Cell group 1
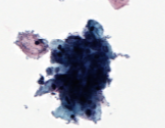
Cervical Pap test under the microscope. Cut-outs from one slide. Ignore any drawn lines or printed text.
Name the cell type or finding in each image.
This shows Gardnerella vaginalis (shift in flora suggestive of bacterial vaginosis).
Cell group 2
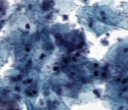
Read as Gardnerella vaginalis (shift in flora suggestive of bacterial vaginosis).
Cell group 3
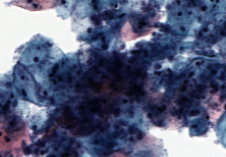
The finding here is Gardnerella vaginalis (shift in flora suggestive of bacterial vaginosis).
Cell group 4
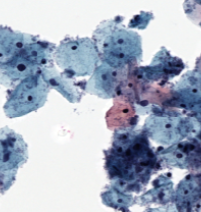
Interpretation: Gardnerella vaginalis (shift in flora suggestive of bacterial vaginosis).
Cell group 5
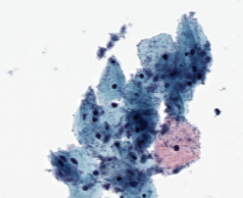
Read as Gardnerella vaginalis (shift in flora suggestive of bacterial vaginosis).
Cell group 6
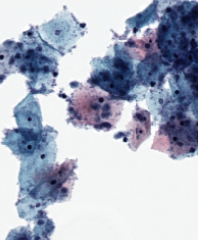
Interpretation: Gardnerella vaginalis (shift in flora suggestive of bacterial vaginosis).
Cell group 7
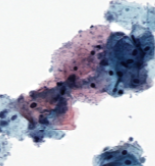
Gardnerella vaginalis (shift in flora suggestive of bacterial vaginosis). Category: organism.
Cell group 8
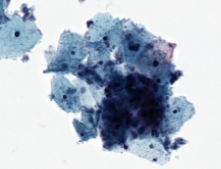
This shows Gardnerella vaginalis (shift in flora suggestive of bacterial vaginosis).